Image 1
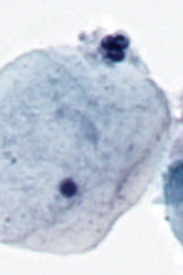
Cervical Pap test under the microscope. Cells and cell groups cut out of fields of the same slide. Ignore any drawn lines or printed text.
Superficial squamous cell(s).
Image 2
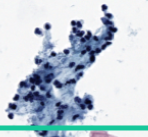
The finding here is polymorphonuclear neutrophil(s).
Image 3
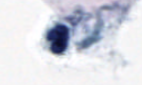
Interpretation: polymorphonuclear neutrophil(s).